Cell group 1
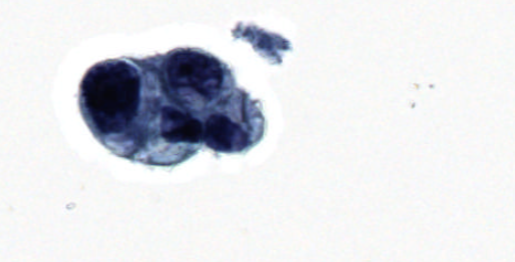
Cervical Pap test under the microscope.
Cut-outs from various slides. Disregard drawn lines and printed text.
Interpretation: atypical glandular cells, favor neoplastic (AGC-FN).
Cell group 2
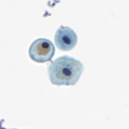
This shows parabasal cell(s).
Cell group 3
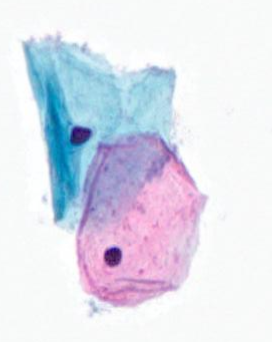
Read as superficial squamous cell(s).
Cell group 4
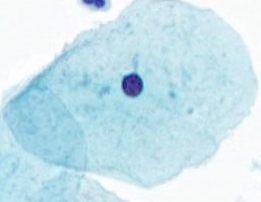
The finding here is superficial squamous cell(s).
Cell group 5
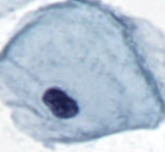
Superficial squamous cell(s). Category: normal cellular component.
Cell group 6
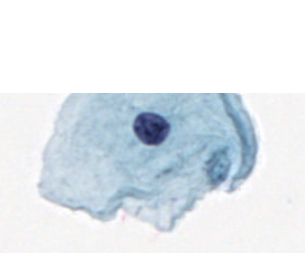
This shows intermediate squamous cell(s).
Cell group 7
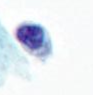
Interpretation: histiocyte(s).
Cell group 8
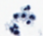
Read as neutrophil(s).